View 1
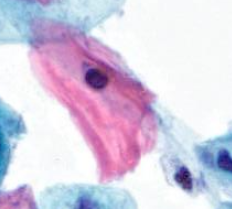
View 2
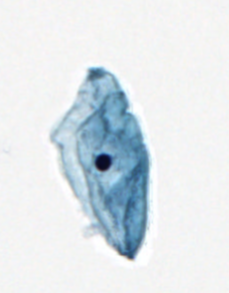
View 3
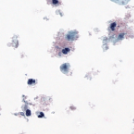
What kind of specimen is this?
Cervical cytology, Papanicolaou stain.
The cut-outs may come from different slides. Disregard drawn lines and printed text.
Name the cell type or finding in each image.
View 1: superficial squamous cell(s)
View 2: superficial squamous cell(s)
View 3: Trichomonas vaginalis